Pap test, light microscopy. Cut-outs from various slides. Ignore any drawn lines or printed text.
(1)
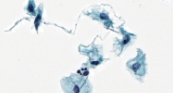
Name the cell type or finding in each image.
Seen here: Candida spp. (category: organism).
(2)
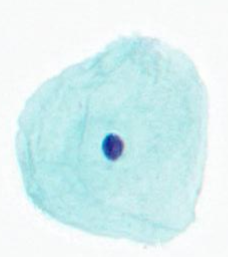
Seen here: superficial squamous cell(s) (category: normal cellular component).
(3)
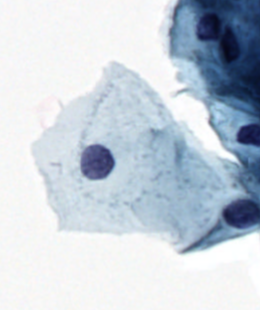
The finding here is intermediate squamous cell(s).
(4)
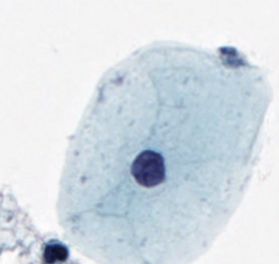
Intermediate squamous cell(s).
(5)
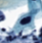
Read as LSIL.
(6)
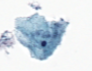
Seen here: shift in flora suggestive of bacterial vaginosis (category: organism).